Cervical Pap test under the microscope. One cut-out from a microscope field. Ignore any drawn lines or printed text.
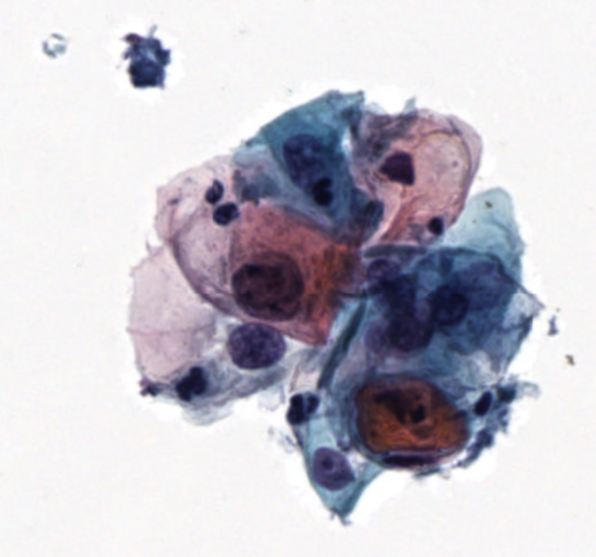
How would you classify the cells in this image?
This shows ASC-US.